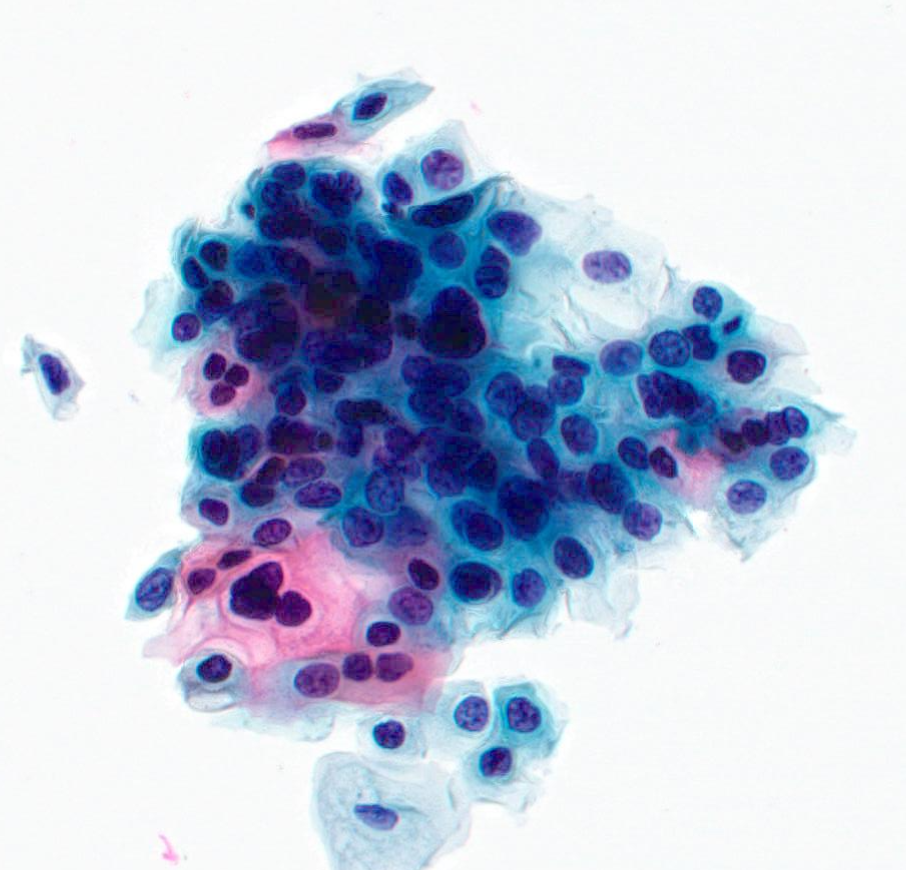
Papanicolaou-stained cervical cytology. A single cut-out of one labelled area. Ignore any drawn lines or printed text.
Atypical squamous cells of undetermined significance (ASC-US). Category: epithelial cell abnormality, squamous.